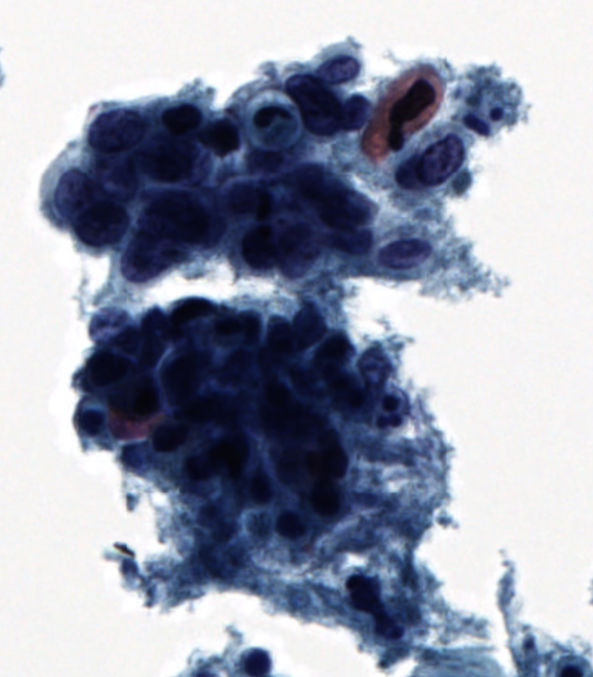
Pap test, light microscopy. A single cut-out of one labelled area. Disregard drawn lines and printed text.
HSIL. Category: epithelial cell abnormality, squamous.